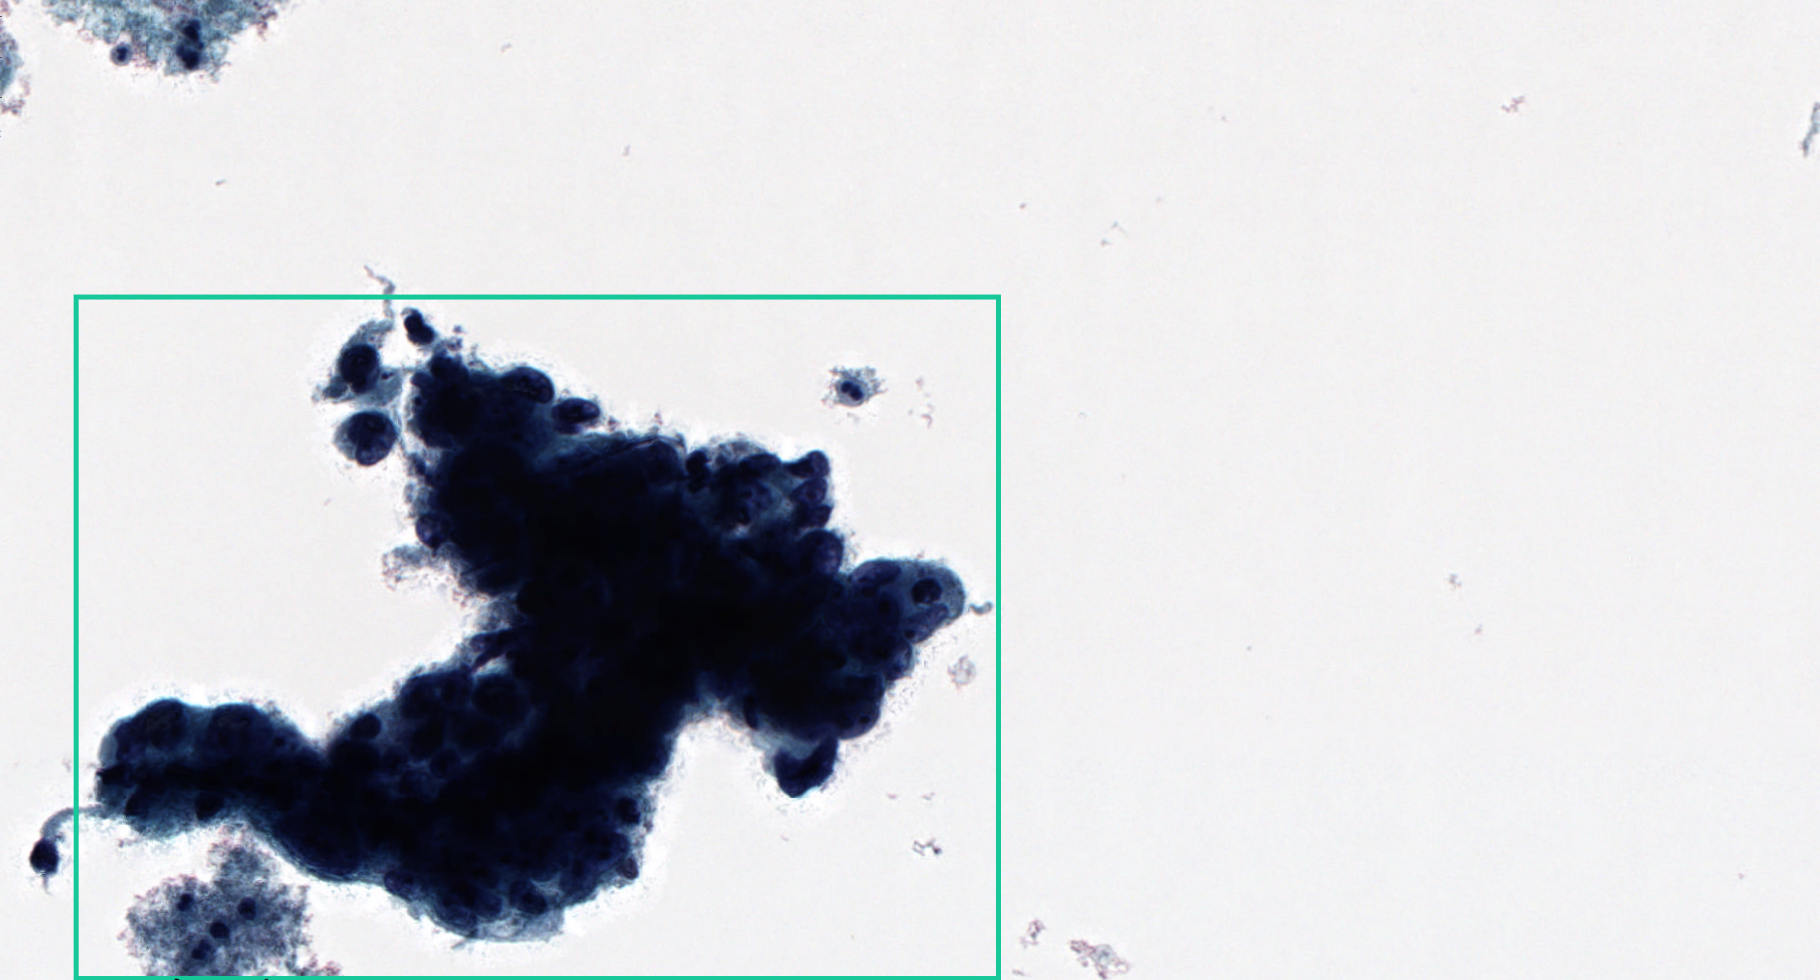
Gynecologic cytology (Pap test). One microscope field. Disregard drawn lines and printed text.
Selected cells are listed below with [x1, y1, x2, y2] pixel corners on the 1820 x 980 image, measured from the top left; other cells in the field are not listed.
1. Atypical glandular cells, not otherwise specified (AGC-NOS): [76, 297, 998, 979]